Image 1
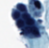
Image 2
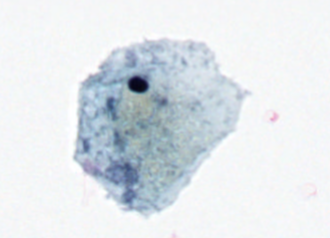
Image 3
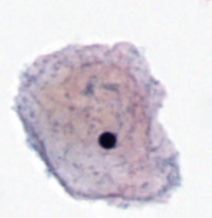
Cervical cytology, Papanicolaou stain.
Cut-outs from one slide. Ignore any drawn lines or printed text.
{"image_1": "endocervical cell(s)", "image_2": "superficial squamous cell(s)", "image_3": "superficial squamous cell(s)"}